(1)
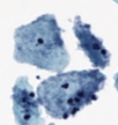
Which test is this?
Pap test, light microscopy.
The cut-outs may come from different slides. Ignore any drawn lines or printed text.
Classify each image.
Read as Gardnerella vaginalis (shift in flora suggestive of bacterial vaginosis).
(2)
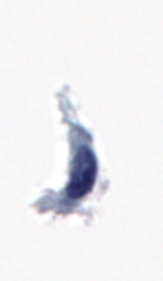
Read as endocervical cell(s).
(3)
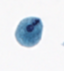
Seen here: squamous metaplasia (category: non-neoplastic finding).